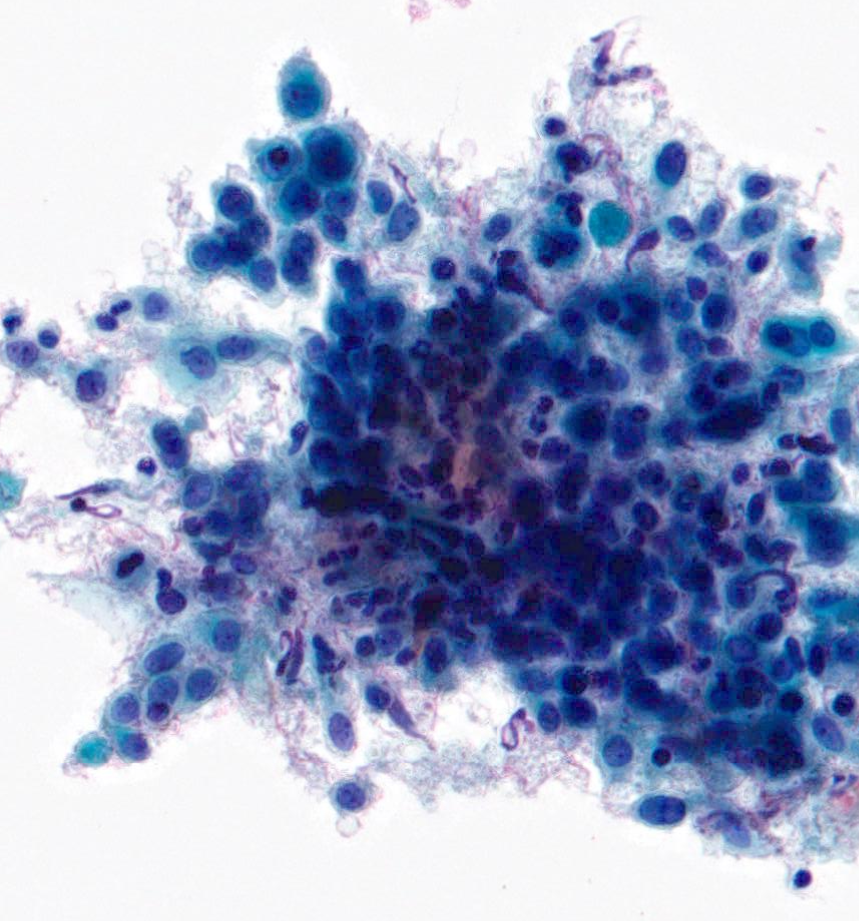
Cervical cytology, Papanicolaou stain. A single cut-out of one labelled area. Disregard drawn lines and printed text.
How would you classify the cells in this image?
Seen here: HSIL (category: epithelial cell abnormality, squamous).